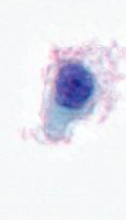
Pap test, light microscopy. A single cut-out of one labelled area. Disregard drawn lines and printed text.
{"finding": "endocervical cell(s)", "category": "normal cellular component"}